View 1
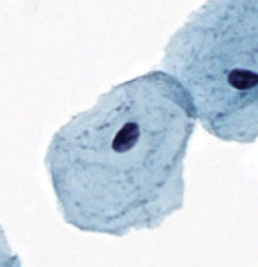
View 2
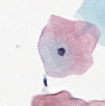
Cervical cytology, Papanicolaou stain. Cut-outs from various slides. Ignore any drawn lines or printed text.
View 1: intermediate squamous cell(s)
View 2: superficial squamous cell(s)